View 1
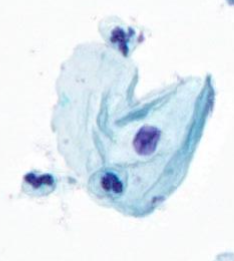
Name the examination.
Cervical Pap test under the microscope.
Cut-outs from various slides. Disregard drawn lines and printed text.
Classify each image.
The finding here is intermediate squamous cell(s).
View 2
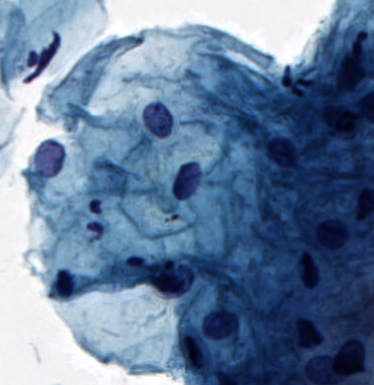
The finding here is intermediate squamous cell(s).
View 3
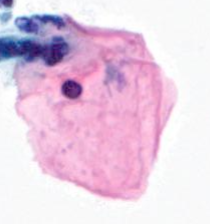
This shows superficial squamous cell(s).
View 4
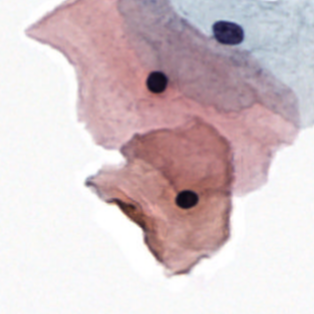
Superficial squamous cell(s).
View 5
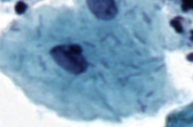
Parabasal cell(s). Category: normal cellular component.
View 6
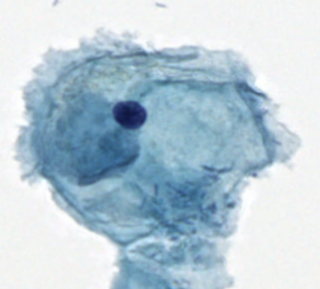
The finding here is intermediate squamous cell(s).